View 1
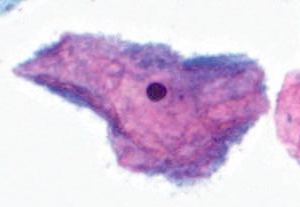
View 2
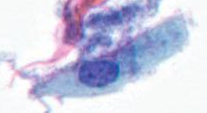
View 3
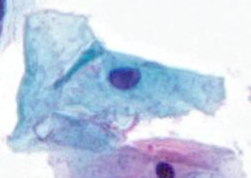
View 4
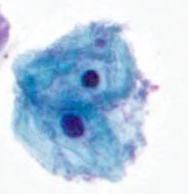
Papanicolaou-stained cervical cytology.
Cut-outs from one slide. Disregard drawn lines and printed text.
View 1: Gardnerella vaginalis
View 2: squamous metaplasia
View 3: intermediate squamous cell(s)
View 4: Gardnerella vaginalis